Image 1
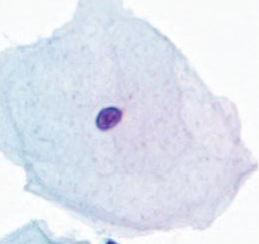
Papanicolaou-stained cervical cytology.
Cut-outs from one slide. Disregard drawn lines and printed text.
This shows superficial squamous cell(s).
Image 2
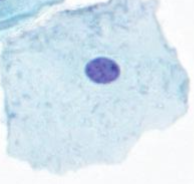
Seen here: intermediate squamous cell(s) (category: normal cellular component).
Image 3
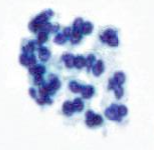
This shows polymorphonuclear neutrophil(s).